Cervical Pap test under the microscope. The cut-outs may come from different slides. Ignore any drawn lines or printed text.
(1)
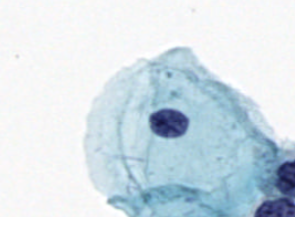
Intermediate squamous cell(s). Category: normal cellular component.
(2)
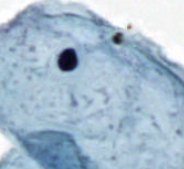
Superficial squamous cell(s).
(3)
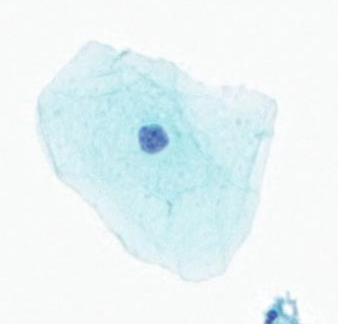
The finding here is intermediate squamous cell(s).
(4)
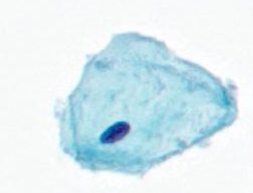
Interpretation: intermediate squamous cell(s).